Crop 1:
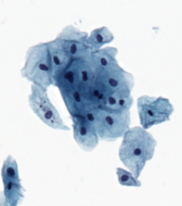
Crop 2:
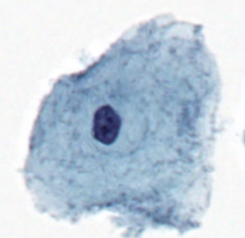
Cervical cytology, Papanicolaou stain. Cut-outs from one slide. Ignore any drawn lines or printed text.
Crop 1: intermediate squamous cell(s)
Crop 2: intermediate squamous cell(s)